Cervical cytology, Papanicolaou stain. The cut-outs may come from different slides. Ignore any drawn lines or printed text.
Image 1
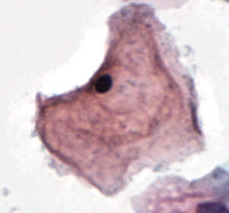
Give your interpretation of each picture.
Superficial squamous cell(s). Category: normal cellular component.
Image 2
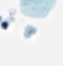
Trichomonas vaginalis. Category: organism.
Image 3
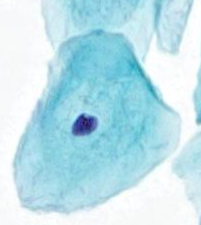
Superficial squamous cell(s). Category: normal cellular component.
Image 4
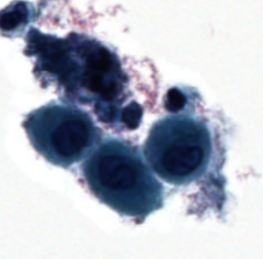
Interpretation: squamous metaplasia.